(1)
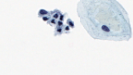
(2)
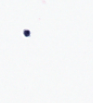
Cervical cytology, Papanicolaou stain.
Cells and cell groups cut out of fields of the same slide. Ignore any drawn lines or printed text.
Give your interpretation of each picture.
Image 1: polymorphonuclear neutrophil(s)
Image 2: polymorphonuclear neutrophil(s)